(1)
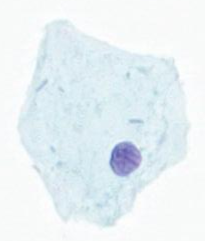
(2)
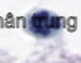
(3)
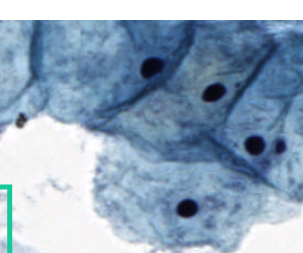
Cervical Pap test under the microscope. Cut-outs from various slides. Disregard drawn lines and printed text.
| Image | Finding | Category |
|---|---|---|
| 1 | intermediate squamous cell(s) | normal cellular component |
| 2 | polymorphonuclear neutrophil(s) | - |
| 3 | shift in flora suggestive of bacterial vaginosis | organism |